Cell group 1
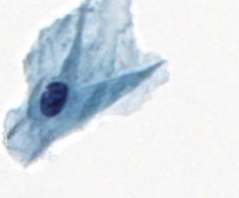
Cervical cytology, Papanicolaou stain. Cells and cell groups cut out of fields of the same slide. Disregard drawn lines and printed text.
{"finding": "intermediate squamous cell(s)", "category": "normal cellular component"}
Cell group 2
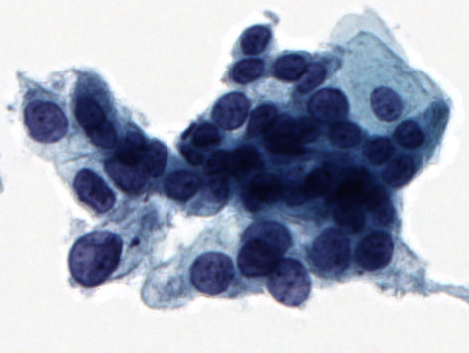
{"finding": "HSIL", "category": "epithelial cell abnormality, squamous"}
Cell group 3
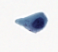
{"finding": "LSIL", "category": "epithelial cell abnormality, squamous"}
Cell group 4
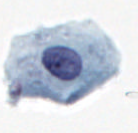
{"finding": "intermediate squamous cell(s)", "category": "normal cellular component"}
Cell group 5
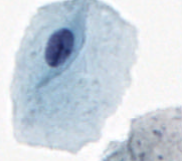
{"finding": "intermediate squamous cell(s)", "category": "normal cellular component"}